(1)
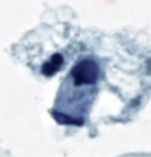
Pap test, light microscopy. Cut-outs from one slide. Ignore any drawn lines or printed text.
{"finding": "endocervical cell(s)", "category": "normal cellular component"}
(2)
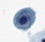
{"finding": "parabasal cell(s)", "category": "normal cellular component"}
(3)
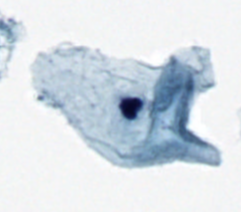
{"finding": "superficial squamous cell(s)", "category": "normal cellular component"}